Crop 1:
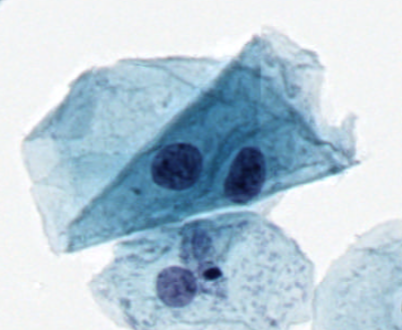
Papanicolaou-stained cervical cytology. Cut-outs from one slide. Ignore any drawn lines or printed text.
{"finding": "intermediate squamous cell(s)", "category": "normal cellular component"}
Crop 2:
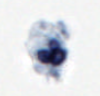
{"finding": "neutrophil(s)"}
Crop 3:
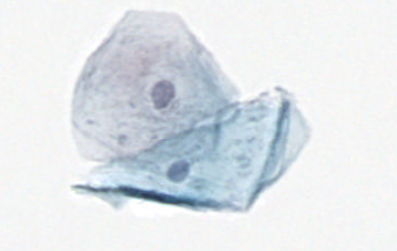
{"finding": "intermediate squamous cell(s)", "category": "normal cellular component"}
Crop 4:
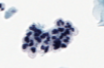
{"finding": "neutrophil(s)"}